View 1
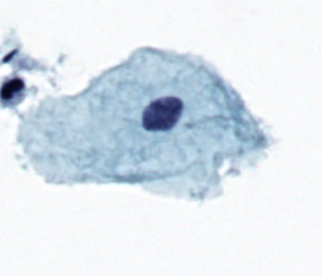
Gynecologic cytology (Pap test).
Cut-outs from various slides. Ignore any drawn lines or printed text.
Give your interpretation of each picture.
The finding here is intermediate squamous cell(s).
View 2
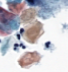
The finding here is keratotic change.
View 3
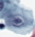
Interpretation: squamous cell(s) with a perinuclear halo.